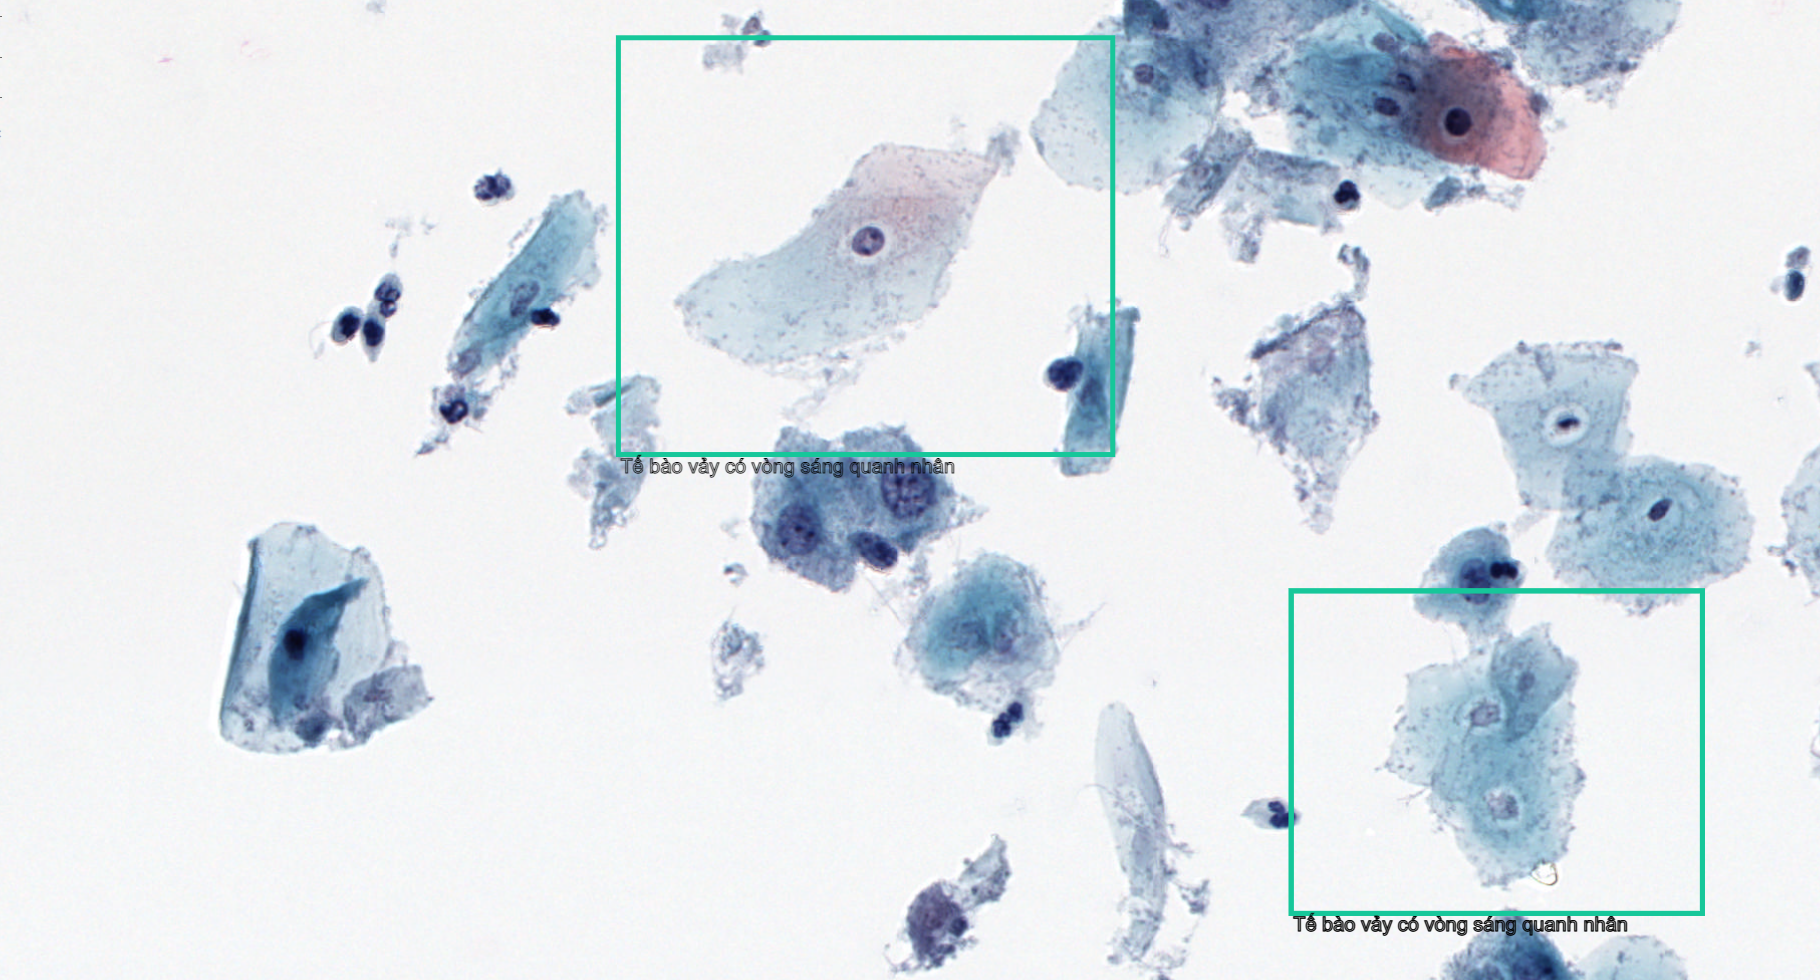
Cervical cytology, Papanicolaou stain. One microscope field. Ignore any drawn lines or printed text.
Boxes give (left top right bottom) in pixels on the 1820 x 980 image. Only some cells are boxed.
- (618 38 1113 455): squamous cell(s) with a perinuclear halo
- (1291 591 1702 913): squamous cell(s) with a perinuclear halo
- (1395 290 1730 555): squamous cell(s) with a perinuclear halo